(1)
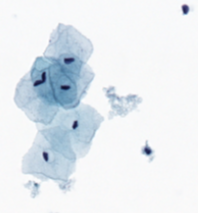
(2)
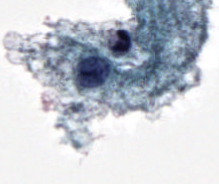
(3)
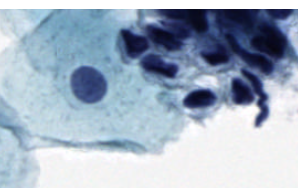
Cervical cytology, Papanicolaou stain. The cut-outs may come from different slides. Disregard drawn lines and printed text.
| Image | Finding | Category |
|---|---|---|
| 1 | superficial squamous cell(s) | normal cellular component |
| 2 | intermediate squamous cell(s) | normal cellular component |
| 3 | intermediate squamous cell(s) | normal cellular component |